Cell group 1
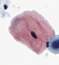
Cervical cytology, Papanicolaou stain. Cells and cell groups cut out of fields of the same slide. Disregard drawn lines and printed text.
{"finding": "superficial squamous cell(s)", "category": "normal cellular component"}
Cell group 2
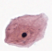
{"finding": "superficial squamous cell(s)", "category": "normal cellular component"}
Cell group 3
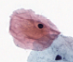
{"finding": "superficial squamous cell(s)", "category": "normal cellular component"}